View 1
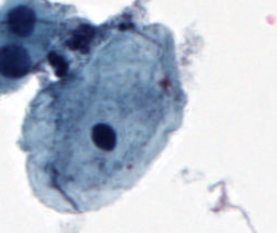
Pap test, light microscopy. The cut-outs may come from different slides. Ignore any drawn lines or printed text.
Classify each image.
Superficial squamous cell(s). Category: normal cellular component.
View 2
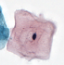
Interpretation: superficial squamous cell(s).
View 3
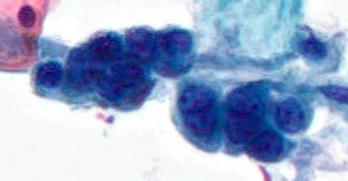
The finding here is endocervical cell(s).
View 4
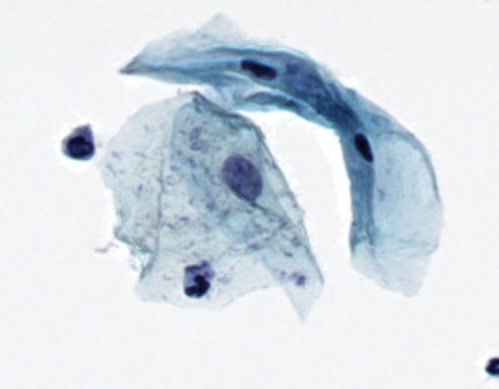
Read as intermediate squamous cell(s).
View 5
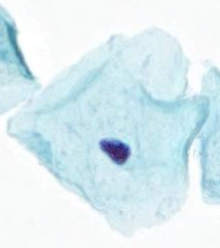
Seen here: intermediate squamous cell(s) (category: normal cellular component).
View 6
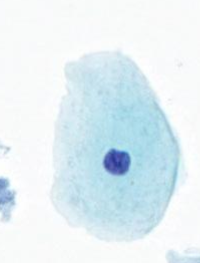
Interpretation: intermediate squamous cell(s).